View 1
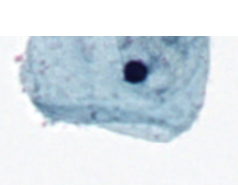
Pap test, light microscopy.
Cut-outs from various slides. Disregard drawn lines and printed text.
Interpretation: superficial squamous cell(s).
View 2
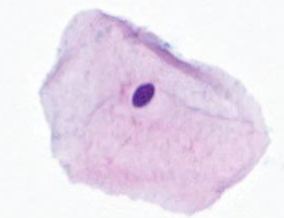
This shows superficial squamous cell(s).